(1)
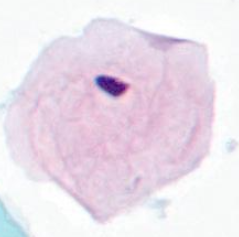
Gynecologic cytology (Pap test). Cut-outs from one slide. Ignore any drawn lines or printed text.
Finding: superficial squamous cell(s)
Category: normal cellular component
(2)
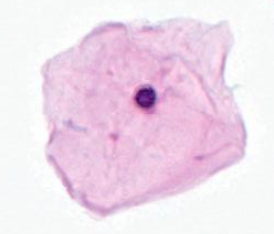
Finding: superficial squamous cell(s)
Category: normal cellular component
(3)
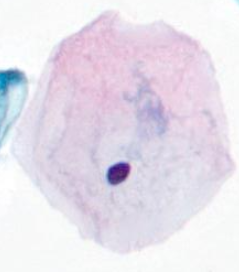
Finding: superficial squamous cell(s)
Category: normal cellular component
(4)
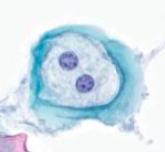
Finding: LSIL
Category: epithelial cell abnormality, squamous
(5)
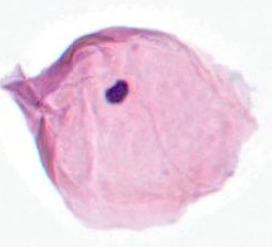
Finding: superficial squamous cell(s)
Category: normal cellular component
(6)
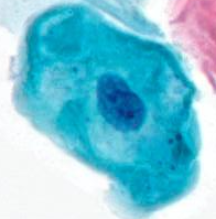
Finding: ASC-US
Category: epithelial cell abnormality, squamous